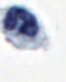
Cervical Pap test under the microscope.
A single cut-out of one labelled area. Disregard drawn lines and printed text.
Finding: polymorphonuclear neutrophil(s)